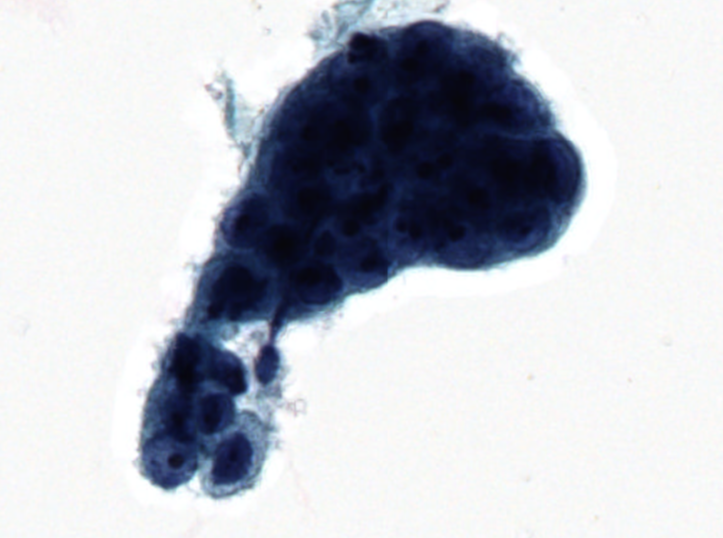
Pap test, light microscopy.
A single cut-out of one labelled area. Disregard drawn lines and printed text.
Endometrial cells.